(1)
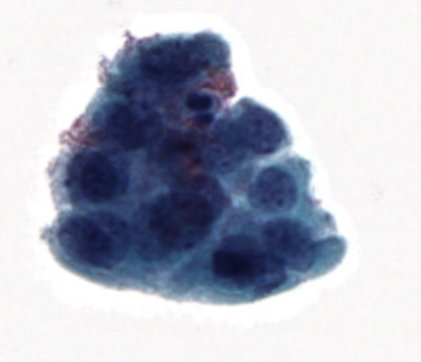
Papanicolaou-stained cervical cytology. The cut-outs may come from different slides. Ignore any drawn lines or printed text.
Finding: squamous metaplasia
Category: non-neoplastic finding
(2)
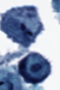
Finding: shift in flora suggestive of bacterial vaginosis
Category: organism
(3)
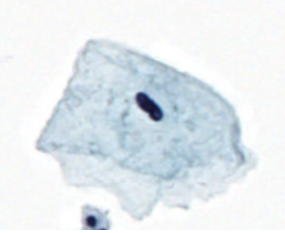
Finding: superficial squamous cell(s)
Category: normal cellular component
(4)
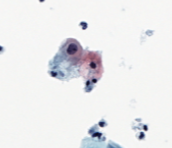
Finding: squamous cell(s) with repair
Category: non-neoplastic finding
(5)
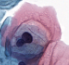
Finding: ASC-US
Category: epithelial cell abnormality, squamous
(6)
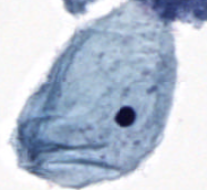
Finding: superficial squamous cell(s)
Category: normal cellular component
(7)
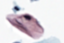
Finding: superficial squamous cell(s)
Category: normal cellular component
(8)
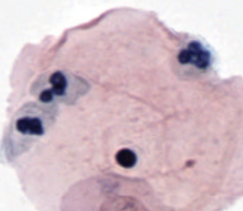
Finding: superficial squamous cell(s)
Category: normal cellular component